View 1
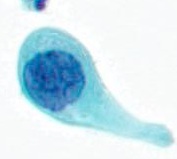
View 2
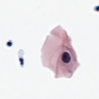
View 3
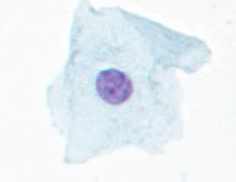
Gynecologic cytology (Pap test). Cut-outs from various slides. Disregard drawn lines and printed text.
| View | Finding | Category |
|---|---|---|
| 1 | HSIL | epithelial cell abnormality, squamous |
| 2 | superficial squamous cell(s) | normal cellular component |
| 3 | intermediate squamous cell(s) | normal cellular component |